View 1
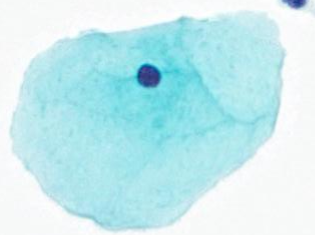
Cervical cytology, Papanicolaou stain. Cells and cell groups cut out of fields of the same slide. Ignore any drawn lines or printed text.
Superficial squamous cell(s).
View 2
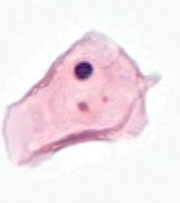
Interpretation: superficial squamous cell(s).
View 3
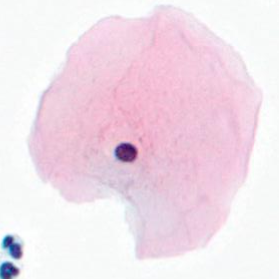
Superficial squamous cell(s).
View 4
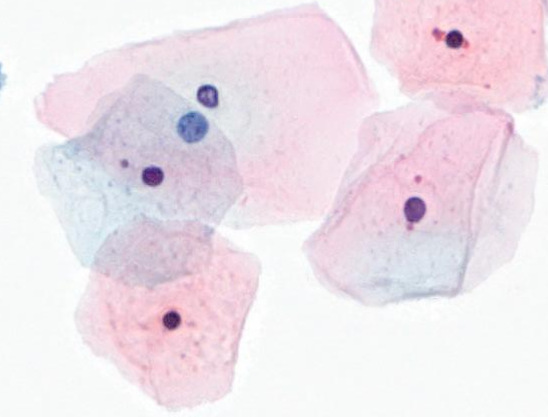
Superficial squamous cell(s). Category: normal cellular component.
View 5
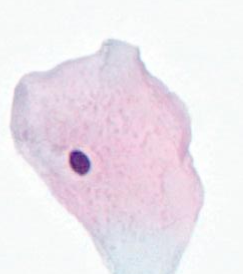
Interpretation: superficial squamous cell(s).
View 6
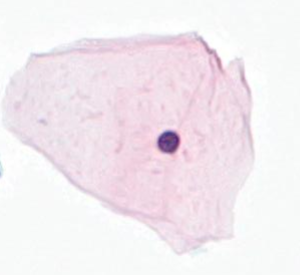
Superficial squamous cell(s). Category: normal cellular component.
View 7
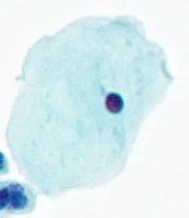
Interpretation: superficial squamous cell(s).
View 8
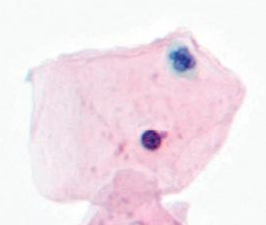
Superficial squamous cell(s). Category: normal cellular component.